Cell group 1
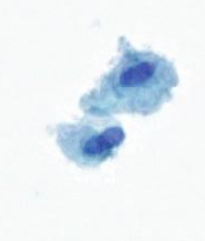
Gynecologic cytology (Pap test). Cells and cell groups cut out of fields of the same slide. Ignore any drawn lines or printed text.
Finding: parabasal cell(s)
Category: normal cellular component
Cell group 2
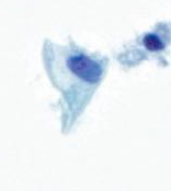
Finding: parabasal cell(s)
Category: normal cellular component
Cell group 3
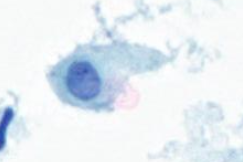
Finding: parabasal cell(s)
Category: normal cellular component
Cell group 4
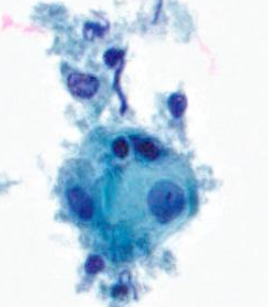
Finding: parabasal cell(s)
Category: normal cellular component
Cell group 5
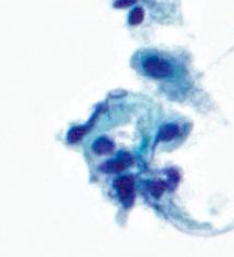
Finding: parabasal cell(s)
Category: normal cellular component
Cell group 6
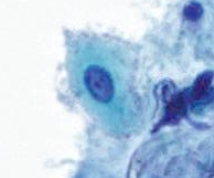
Finding: parabasal cell(s)
Category: normal cellular component